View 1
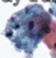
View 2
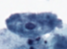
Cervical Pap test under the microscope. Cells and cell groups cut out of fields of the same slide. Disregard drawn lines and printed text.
View 1: Gardnerella vaginalis
View 2: Gardnerella vaginalis